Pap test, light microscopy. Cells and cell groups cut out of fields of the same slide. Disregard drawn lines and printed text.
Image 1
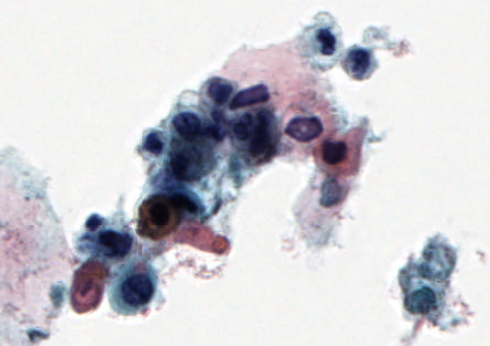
Seen here: high-grade squamous intraepithelial lesion (HSIL) (category: epithelial cell abnormality, squamous).
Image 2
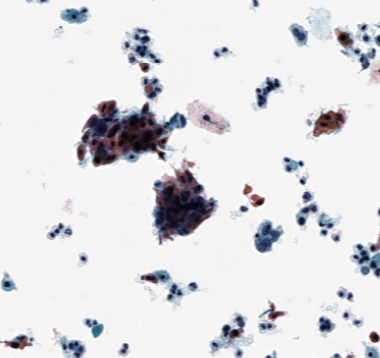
Read as squamous cell carcinoma.
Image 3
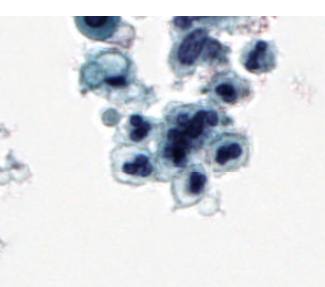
Polymorphonuclear neutrophil(s).
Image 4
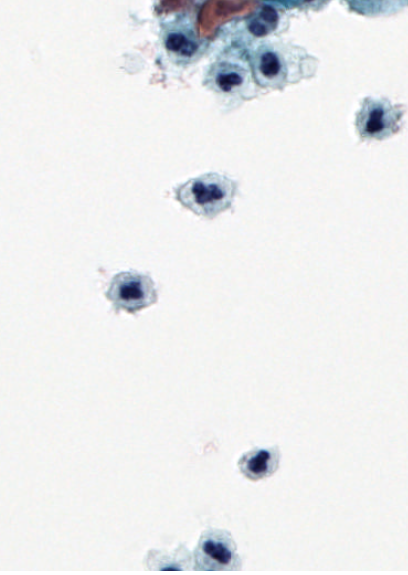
Polymorphonuclear neutrophil(s).
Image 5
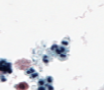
Polymorphonuclear neutrophil(s).
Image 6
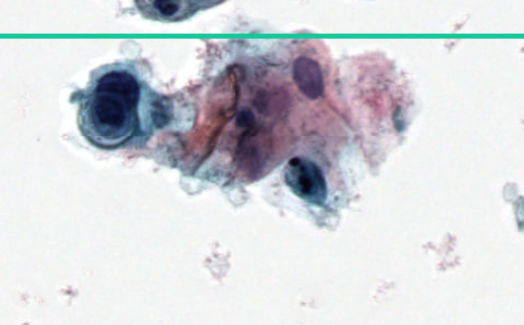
Seen here: high-grade squamous intraepithelial lesion (HSIL) (category: epithelial cell abnormality, squamous).
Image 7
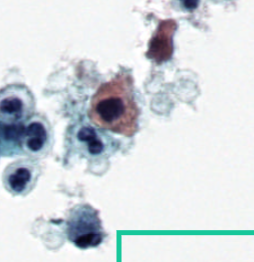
Seen here: high-grade squamous intraepithelial lesion (HSIL) (category: epithelial cell abnormality, squamous).
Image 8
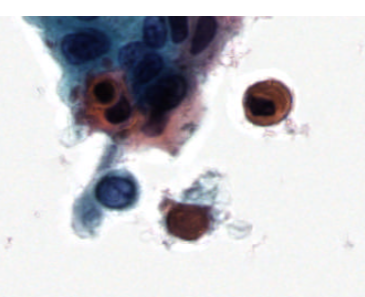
The finding here is squamous cell carcinoma.